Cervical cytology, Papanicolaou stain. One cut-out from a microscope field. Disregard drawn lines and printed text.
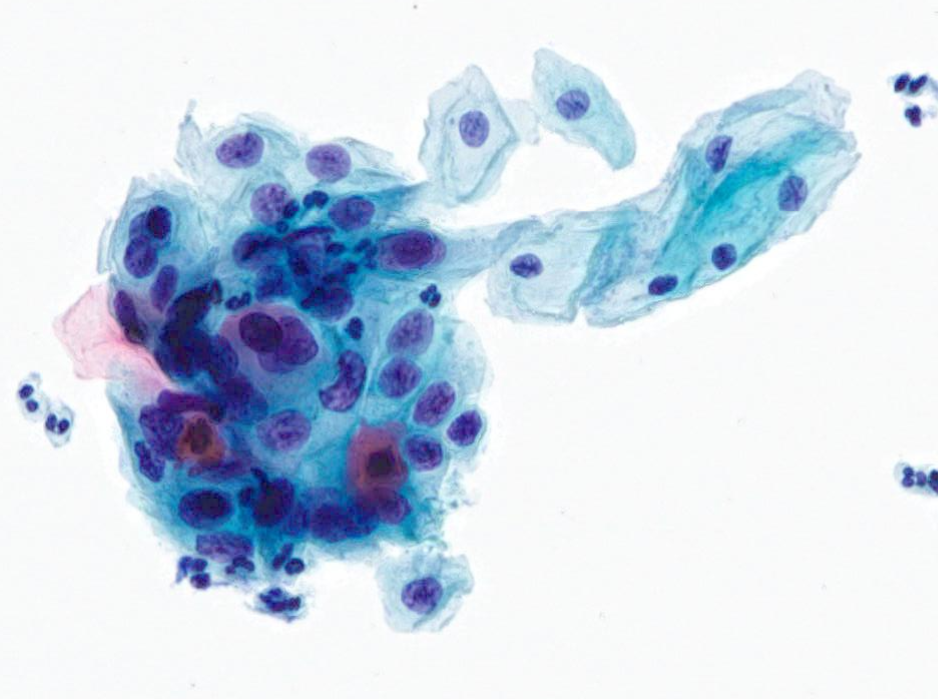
{"finding": "ASC-US", "category": "epithelial cell abnormality, squamous"}